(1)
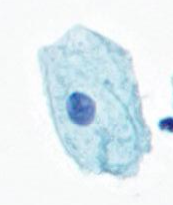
Papanicolaou-stained cervical cytology.
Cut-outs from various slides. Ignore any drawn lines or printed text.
Finding: intermediate squamous cell(s)
Category: normal cellular component
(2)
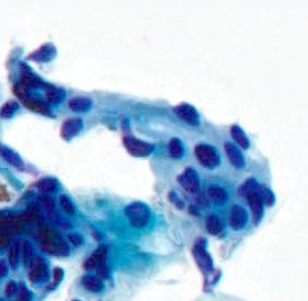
Finding: squamous metaplasia
Category: non-neoplastic finding